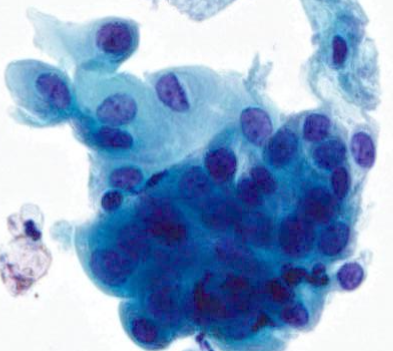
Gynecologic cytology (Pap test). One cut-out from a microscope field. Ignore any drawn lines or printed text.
Finding: squamous metaplasia
Category: non-neoplastic finding